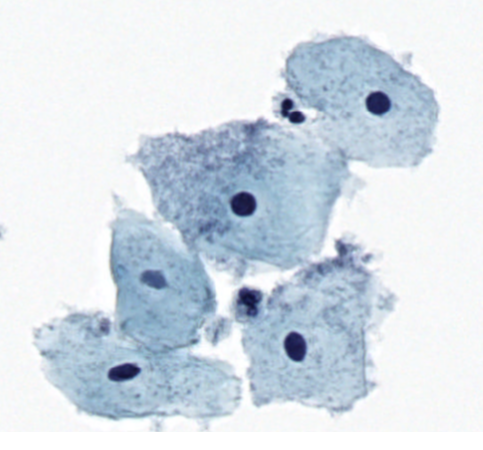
Gynecologic cytology (Pap test).
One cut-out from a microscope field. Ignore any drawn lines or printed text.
The finding here is intermediate squamous cell(s).